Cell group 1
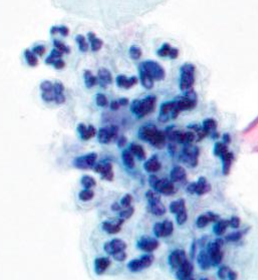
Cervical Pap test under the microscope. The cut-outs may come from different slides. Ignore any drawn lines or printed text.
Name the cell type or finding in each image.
This shows polymorphonuclear neutrophil(s).
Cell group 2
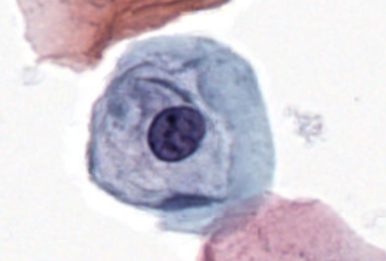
Seen here: low-grade squamous intraepithelial lesion (LSIL) (category: epithelial cell abnormality, squamous).
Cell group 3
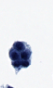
Interpretation: endocervical glandular cell(s).
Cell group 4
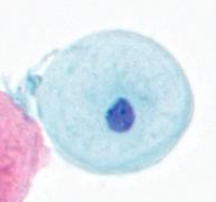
The finding here is intermediate squamous cell(s).
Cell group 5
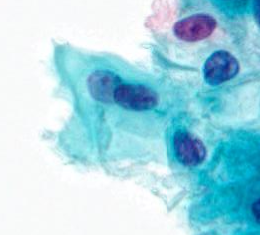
Interpretation: ASC-US.
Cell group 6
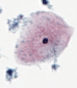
Seen here: superficial squamous cell(s) (category: normal cellular component).
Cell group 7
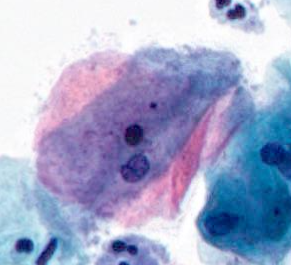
Shift in flora suggestive of bacterial vaginosis.
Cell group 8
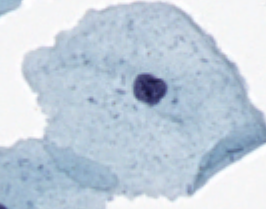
Interpretation: intermediate squamous cell(s).